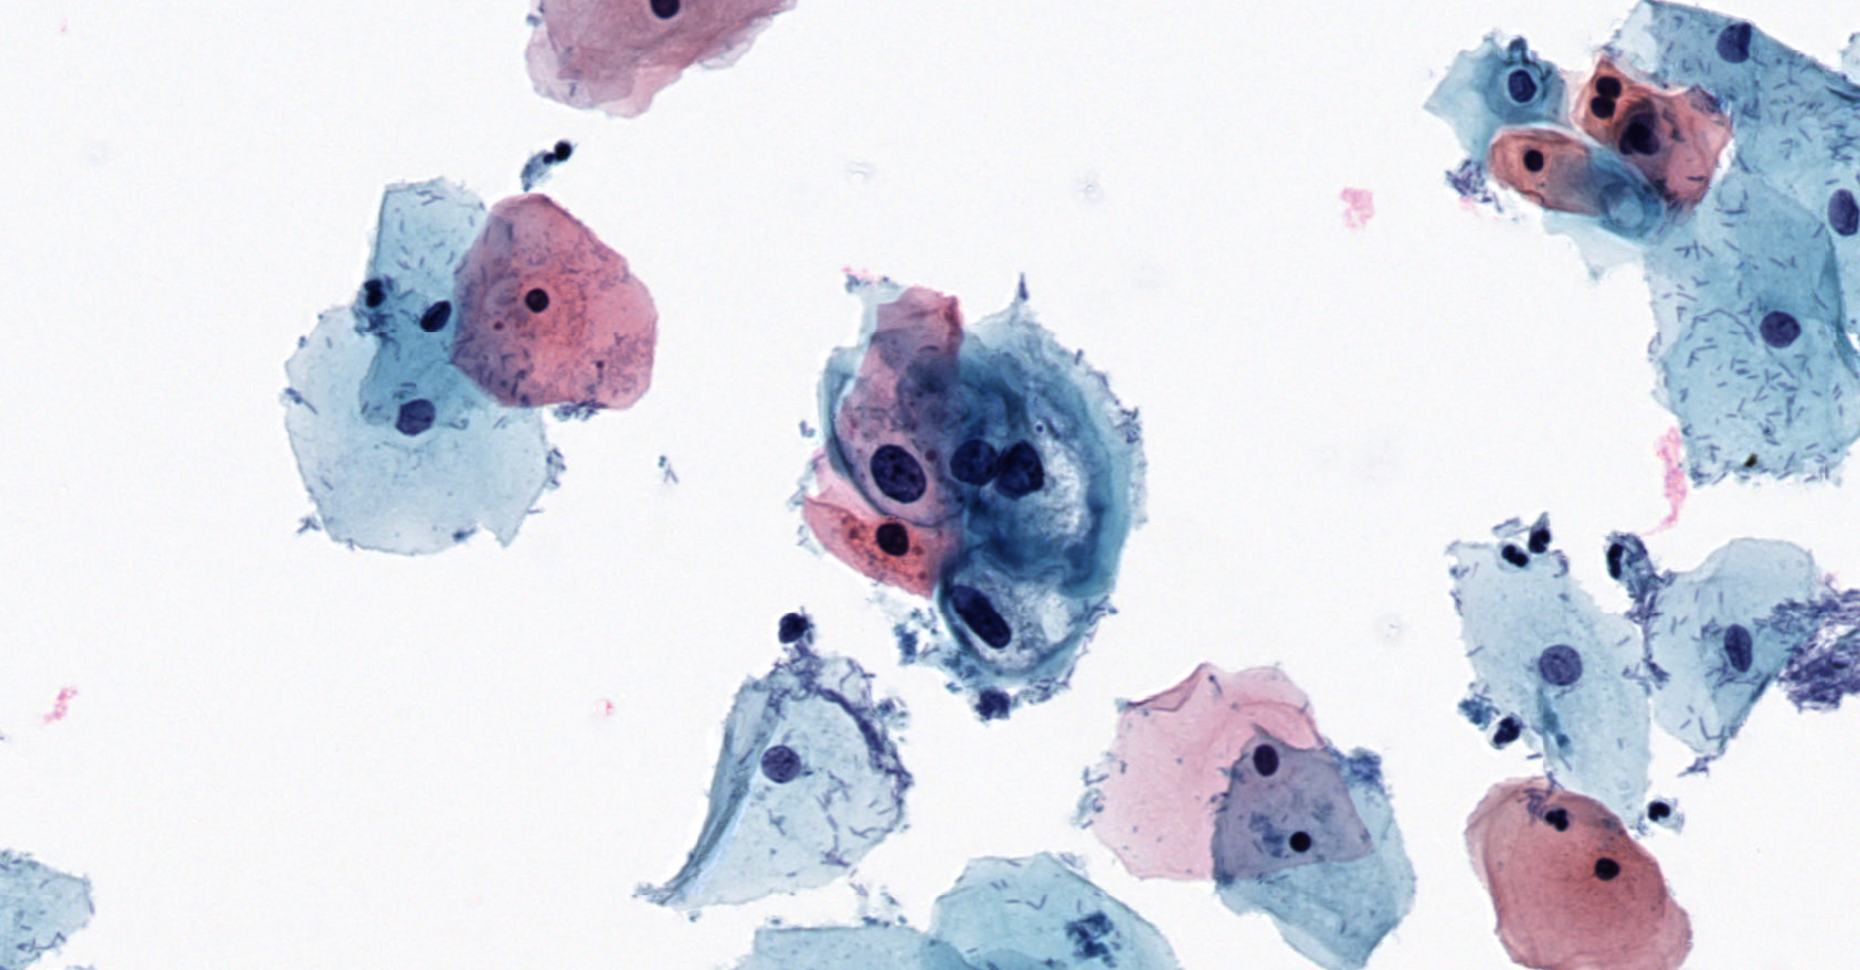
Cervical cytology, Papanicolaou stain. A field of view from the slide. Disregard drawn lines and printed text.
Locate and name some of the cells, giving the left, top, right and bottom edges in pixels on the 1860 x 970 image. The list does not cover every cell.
Superficial squamous cell(s) at left=489, top=0, right=843, bottom=130
Intermediate squamous cell(s) at left=653, top=705, right=933, bottom=945
Superficial squamous cell(s) at left=1101, top=683, right=1447, bottom=963
Intermediate squamous cell(s) at left=1462, top=523, right=1860, bottom=864